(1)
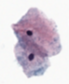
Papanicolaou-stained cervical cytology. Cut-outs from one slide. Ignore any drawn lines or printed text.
Finding: superficial squamous cell(s)
Category: normal cellular component
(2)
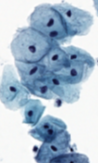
Finding: superficial squamous cell(s)
Category: normal cellular component